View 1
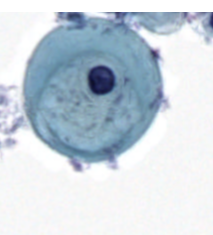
Papanicolaou-stained cervical cytology.
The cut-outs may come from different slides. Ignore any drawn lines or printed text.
Finding: parabasal cell(s)
Category: normal cellular component
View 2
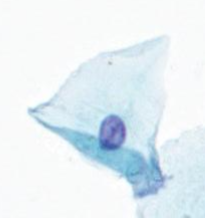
Finding: intermediate squamous cell(s)
Category: normal cellular component
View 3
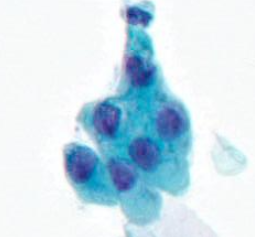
Finding: atypical squamous cells, cannot exclude HSIL (ASC-H)
Category: epithelial cell abnormality, squamous